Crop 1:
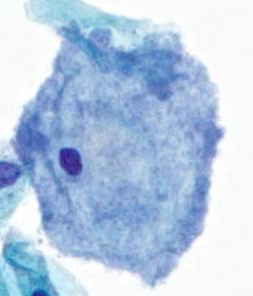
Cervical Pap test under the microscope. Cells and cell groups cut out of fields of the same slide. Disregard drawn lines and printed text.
Gardnerella vaginalis.
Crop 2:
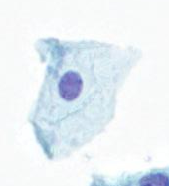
Intermediate squamous cell(s).
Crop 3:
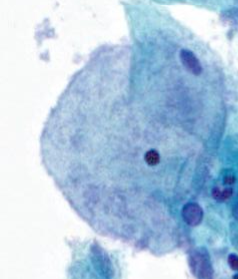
This shows Gardnerella vaginalis.